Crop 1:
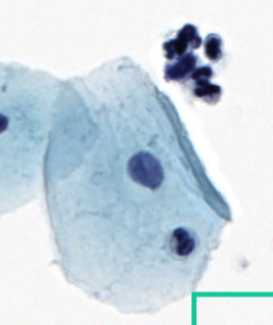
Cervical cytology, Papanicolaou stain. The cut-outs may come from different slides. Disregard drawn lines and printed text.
{"finding": "intermediate squamous cell(s)", "category": "normal cellular component"}
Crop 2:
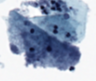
{"finding": "Gardnerella vaginalis", "category": "organism"}